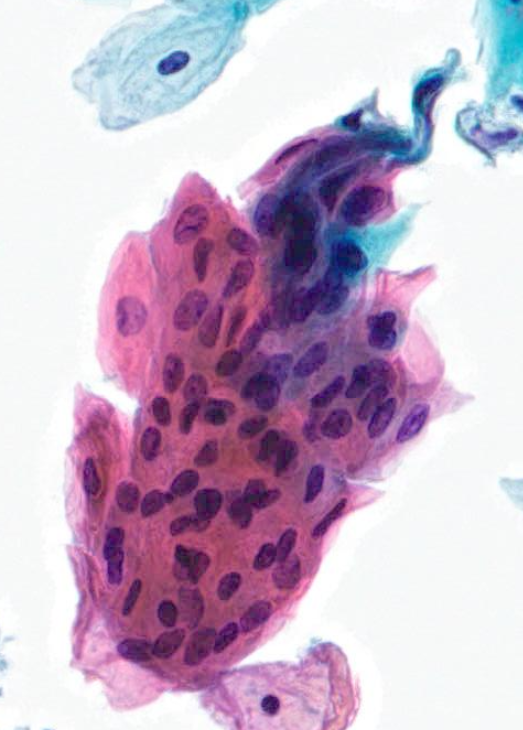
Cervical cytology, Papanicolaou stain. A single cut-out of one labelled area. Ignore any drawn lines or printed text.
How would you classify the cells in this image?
ASC-US.